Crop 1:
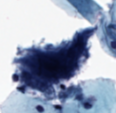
Papanicolaou-stained cervical cytology.
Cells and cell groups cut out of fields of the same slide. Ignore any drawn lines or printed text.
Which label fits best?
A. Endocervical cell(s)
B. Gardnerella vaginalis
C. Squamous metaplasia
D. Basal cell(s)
B. Gardnerella vaginalis
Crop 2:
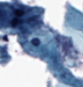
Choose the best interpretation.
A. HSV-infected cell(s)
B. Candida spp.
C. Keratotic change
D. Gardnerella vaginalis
D. Gardnerella vaginalis